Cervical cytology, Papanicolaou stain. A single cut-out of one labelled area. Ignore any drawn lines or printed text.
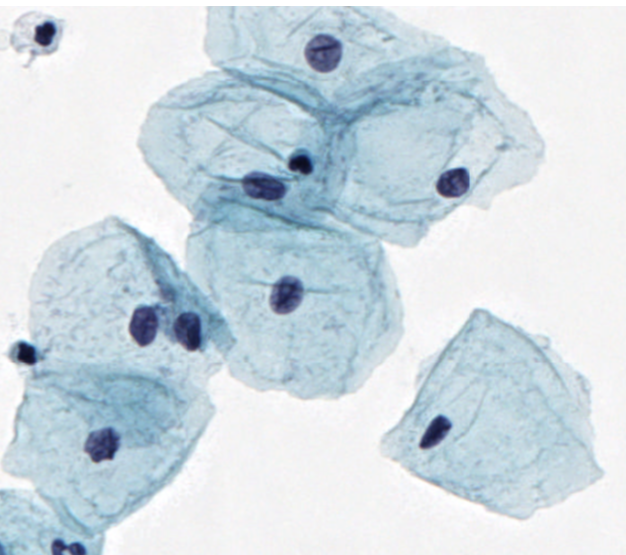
Finding: intermediate squamous cell(s)
Category: normal cellular component